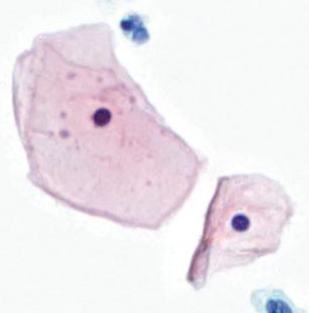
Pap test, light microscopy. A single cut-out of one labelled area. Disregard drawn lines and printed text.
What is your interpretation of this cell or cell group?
Seen here: superficial squamous cell(s) (category: normal cellular component).